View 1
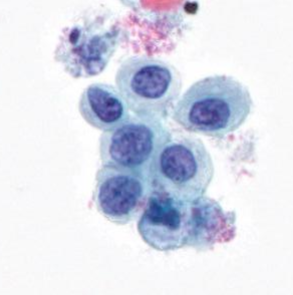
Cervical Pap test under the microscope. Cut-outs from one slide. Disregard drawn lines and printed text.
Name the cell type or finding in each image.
Read as HSIL.
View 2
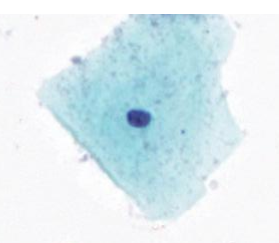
Superficial squamous cell(s). Category: normal cellular component.
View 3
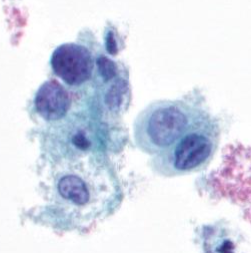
Interpretation: HSIL.